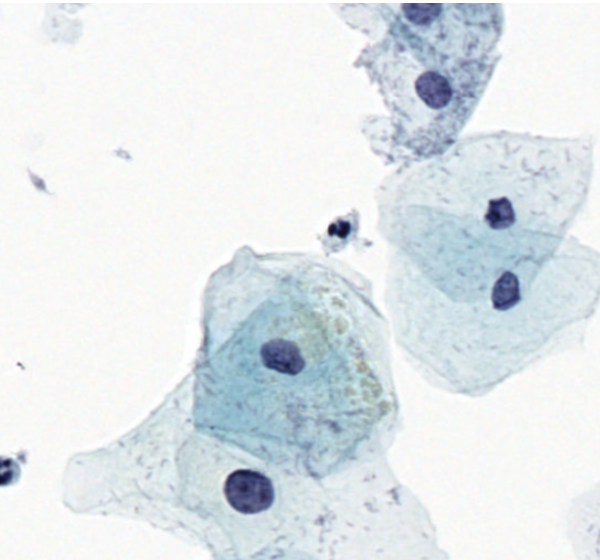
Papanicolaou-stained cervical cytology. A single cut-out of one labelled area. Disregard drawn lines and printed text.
Read as intermediate squamous cell(s).